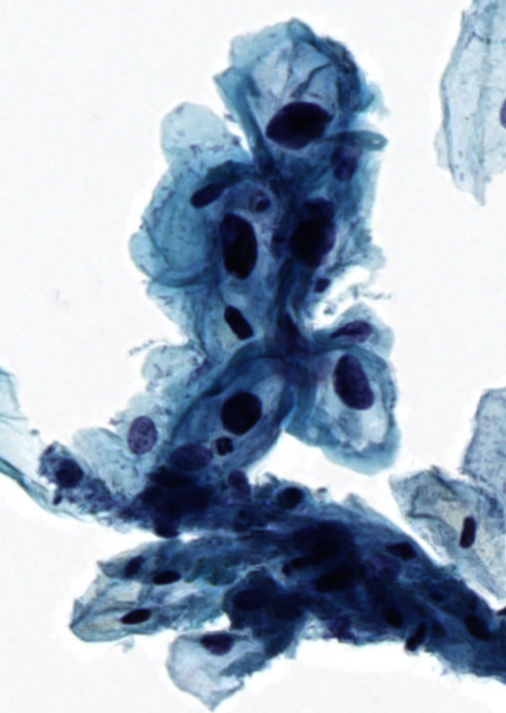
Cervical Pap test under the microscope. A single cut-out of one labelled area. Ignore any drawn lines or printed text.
Read as low-grade squamous intraepithelial lesion (LSIL).